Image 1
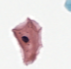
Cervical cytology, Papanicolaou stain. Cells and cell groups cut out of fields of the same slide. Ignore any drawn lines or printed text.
Superficial squamous cell(s).
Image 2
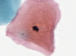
Superficial squamous cell(s).
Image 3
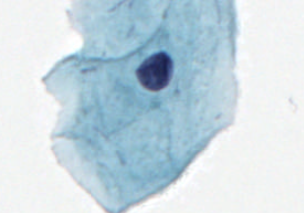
Interpretation: intermediate squamous cell(s).
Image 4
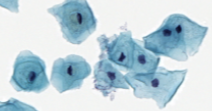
The finding here is intermediate squamous cell(s).
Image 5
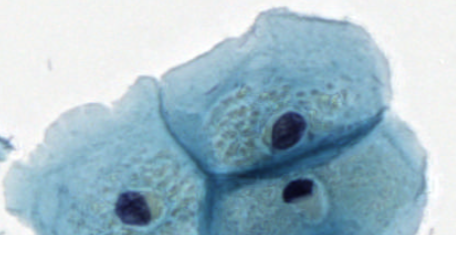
The finding here is intermediate squamous cell(s).
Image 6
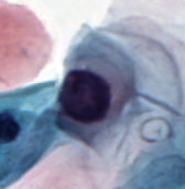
LSIL. Category: epithelial cell abnormality, squamous.
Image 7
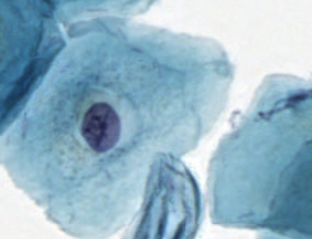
The finding here is intermediate squamous cell(s).
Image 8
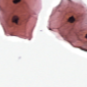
Superficial squamous cell(s).